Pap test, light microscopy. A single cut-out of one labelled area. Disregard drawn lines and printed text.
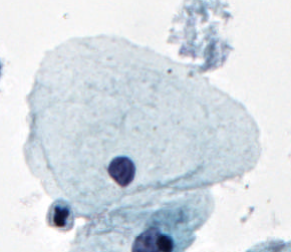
Seen here: intermediate squamous cell(s) (category: normal cellular component).